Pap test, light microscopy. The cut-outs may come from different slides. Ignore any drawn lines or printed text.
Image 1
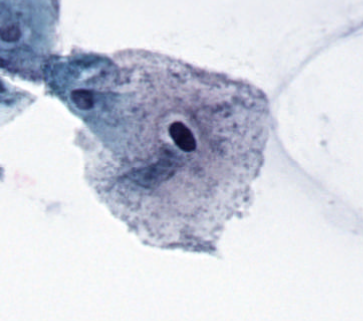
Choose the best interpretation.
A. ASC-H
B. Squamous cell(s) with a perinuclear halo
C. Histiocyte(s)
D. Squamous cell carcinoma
B. Squamous cell(s) with a perinuclear halo
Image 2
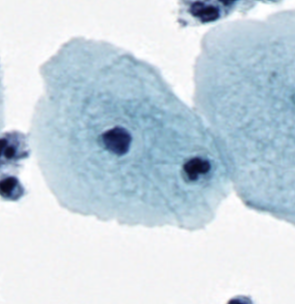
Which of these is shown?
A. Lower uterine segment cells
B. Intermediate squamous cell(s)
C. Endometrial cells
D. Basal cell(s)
B. Intermediate squamous cell(s)
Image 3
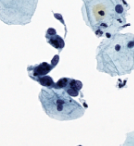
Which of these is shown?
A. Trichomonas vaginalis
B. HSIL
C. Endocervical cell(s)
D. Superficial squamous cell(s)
B. HSIL